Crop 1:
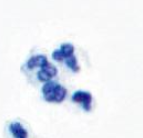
Papanicolaou-stained cervical cytology.
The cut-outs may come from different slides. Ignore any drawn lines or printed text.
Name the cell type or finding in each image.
Interpretation: neutrophil(s).
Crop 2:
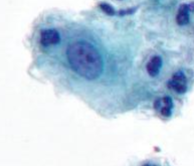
Squamous cell(s) with repair. Category: non-neoplastic finding.
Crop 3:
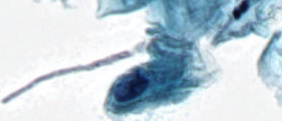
Fungal organisms morphologically consistent with Candida spp.
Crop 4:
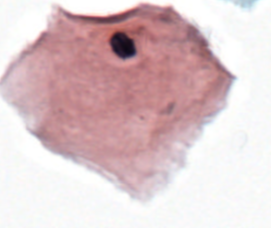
This shows superficial squamous cell(s).
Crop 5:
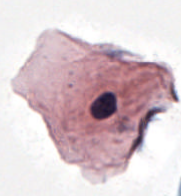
Seen here: superficial squamous cell(s) (category: normal cellular component).
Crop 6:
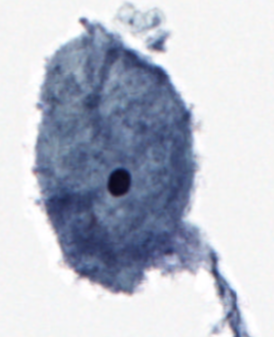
This shows Gardnerella vaginalis (shift in flora suggestive of bacterial vaginosis).
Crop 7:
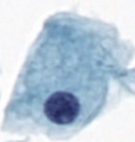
Intermediate squamous cell(s).
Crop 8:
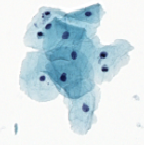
Interpretation: intermediate squamous cell(s).